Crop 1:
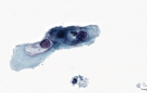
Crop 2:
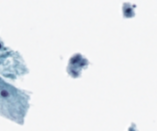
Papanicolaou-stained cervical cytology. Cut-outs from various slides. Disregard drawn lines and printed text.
Crop 1: low-grade squamous intraepithelial lesion (LSIL)
Crop 2: Trichomonas vaginalis